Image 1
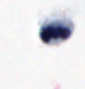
Pap test, light microscopy.
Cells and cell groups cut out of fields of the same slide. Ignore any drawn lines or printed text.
This shows polymorphonuclear neutrophil(s).
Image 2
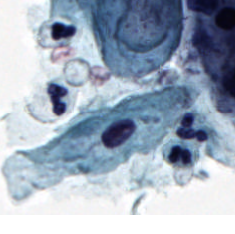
Intermediate squamous cell(s).
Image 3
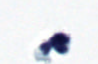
This shows polymorphonuclear neutrophil(s).
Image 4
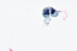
This shows polymorphonuclear neutrophil(s).